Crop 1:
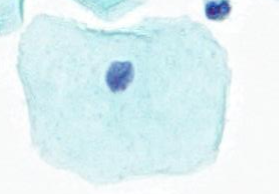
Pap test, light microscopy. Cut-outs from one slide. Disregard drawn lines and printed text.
Intermediate squamous cell(s).
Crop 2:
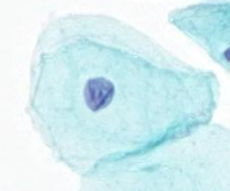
Intermediate squamous cell(s). Category: normal cellular component.
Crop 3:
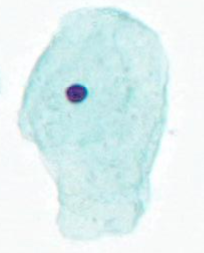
Superficial squamous cell(s). Category: normal cellular component.
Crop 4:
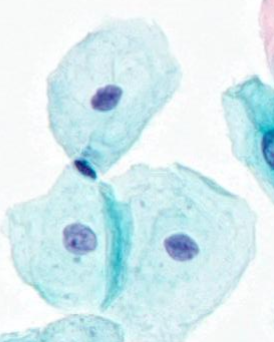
The finding here is intermediate squamous cell(s).
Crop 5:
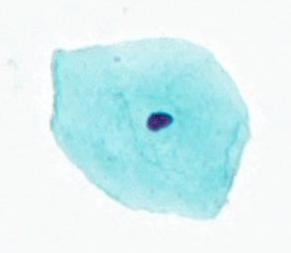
Seen here: superficial squamous cell(s) (category: normal cellular component).
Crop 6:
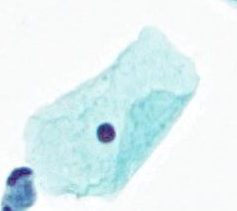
Read as superficial squamous cell(s).